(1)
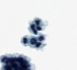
Papanicolaou-stained cervical cytology.
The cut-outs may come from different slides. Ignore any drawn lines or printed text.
Interpretation: neutrophil(s).
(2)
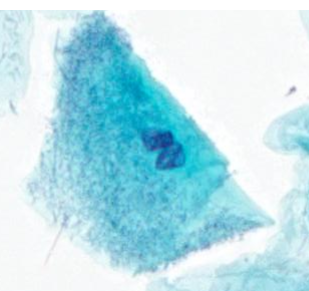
This shows intermediate squamous cell(s).
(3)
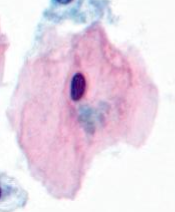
Superficial squamous cell(s). Category: normal cellular component.